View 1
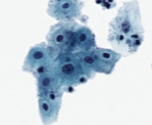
Gynecologic cytology (Pap test).
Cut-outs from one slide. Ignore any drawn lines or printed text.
Intermediate squamous cell(s).
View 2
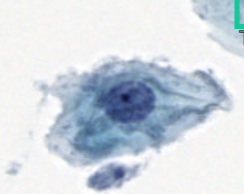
Squamous cell(s) with repair.